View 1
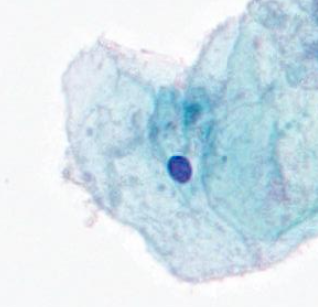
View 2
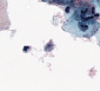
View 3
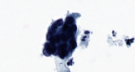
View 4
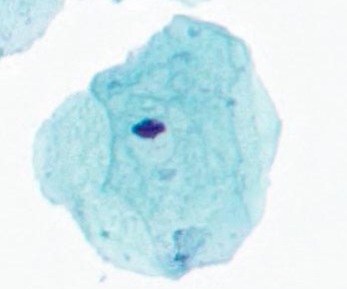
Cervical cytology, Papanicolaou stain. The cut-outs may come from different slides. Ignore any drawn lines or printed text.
View 1: superficial squamous cell(s)
View 2: Trichomonas vaginalis
View 3: HSIL
View 4: superficial squamous cell(s)